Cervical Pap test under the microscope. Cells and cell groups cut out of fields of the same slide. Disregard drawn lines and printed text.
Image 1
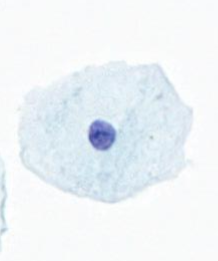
Read as intermediate squamous cell(s).
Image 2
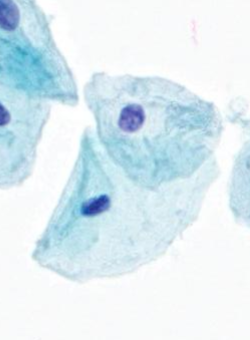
Seen here: intermediate squamous cell(s) (category: normal cellular component).
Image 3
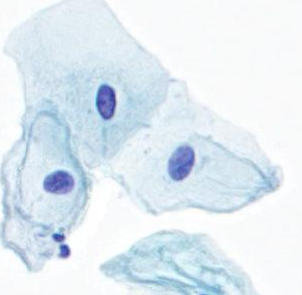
This shows intermediate squamous cell(s).